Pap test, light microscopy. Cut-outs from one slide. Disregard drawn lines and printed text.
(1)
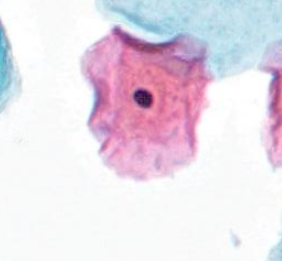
Finding: superficial squamous cell(s)
Category: normal cellular component
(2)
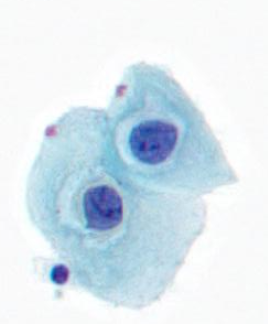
Finding: LSIL
Category: epithelial cell abnormality, squamous
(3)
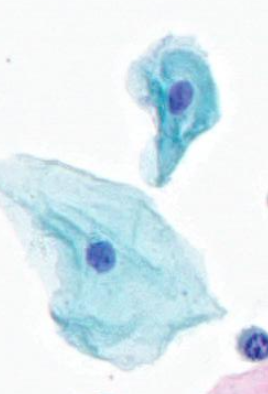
Finding: ASC-US
Category: epithelial cell abnormality, squamous
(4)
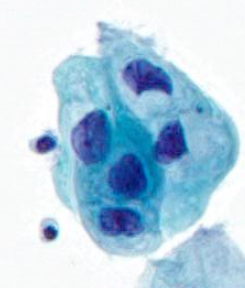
Finding: LSIL
Category: epithelial cell abnormality, squamous
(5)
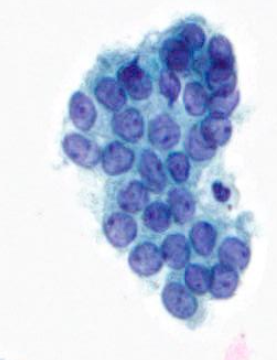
Finding: endocervical glandular cell(s)
Category: normal cellular component
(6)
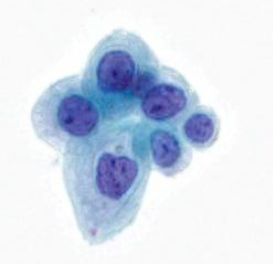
Finding: high-grade squamous intraepithelial lesion (HSIL)
Category: epithelial cell abnormality, squamous
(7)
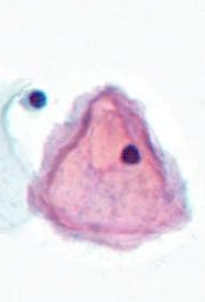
Finding: superficial squamous cell(s)
Category: normal cellular component
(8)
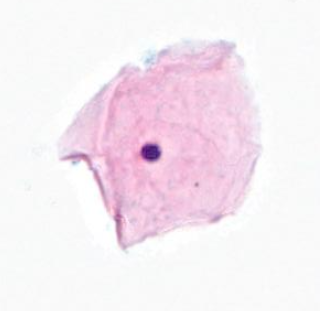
Finding: superficial squamous cell(s)
Category: normal cellular component